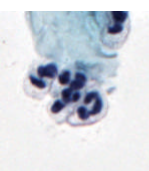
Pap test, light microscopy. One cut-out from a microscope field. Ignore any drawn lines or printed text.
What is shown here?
This shows neutrophil(s).